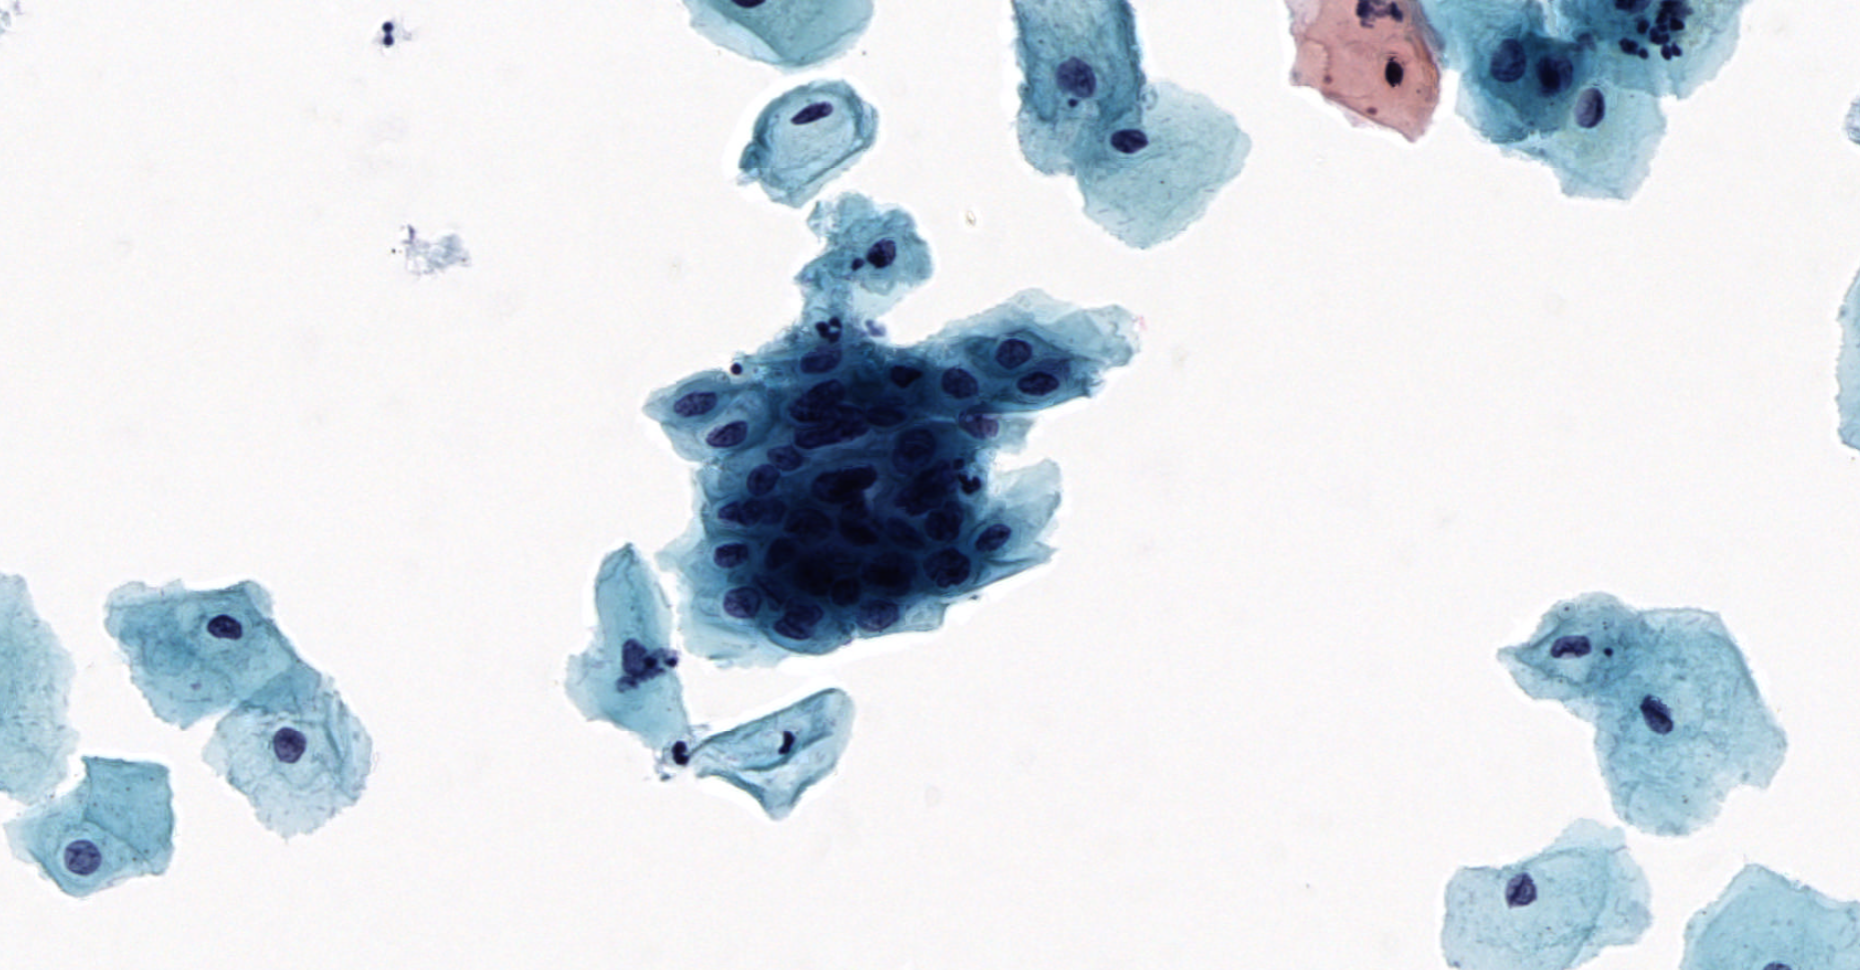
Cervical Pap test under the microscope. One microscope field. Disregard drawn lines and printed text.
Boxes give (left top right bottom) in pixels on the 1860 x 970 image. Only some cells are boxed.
- (4 530 503 914): intermediate squamous cell(s)
- (612 308 1152 671): high-grade squamous intraepithelial lesion (HSIL)
- (710 53 922 204): intermediate squamous cell(s)
- (946 0 1261 248): intermediate squamous cell(s)
- (1254 0 1447 145): superficial squamous cell(s)
- (1561 525 1788 918): intermediate squamous cell(s)